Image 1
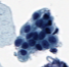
Cervical Pap test under the microscope.
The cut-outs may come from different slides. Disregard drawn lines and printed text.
Interpretation: squamous metaplasia.
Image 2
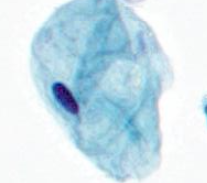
Interpretation: superficial squamous cell(s).
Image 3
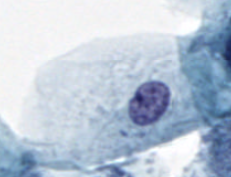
This shows intermediate squamous cell(s).
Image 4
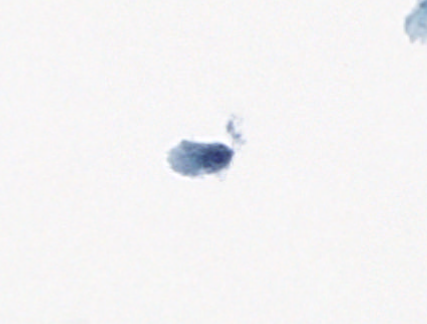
Interpretation: Trichomonas vaginalis.
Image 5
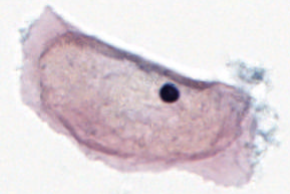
Interpretation: superficial squamous cell(s).
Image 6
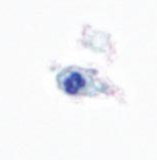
The finding here is polymorphonuclear neutrophil(s).
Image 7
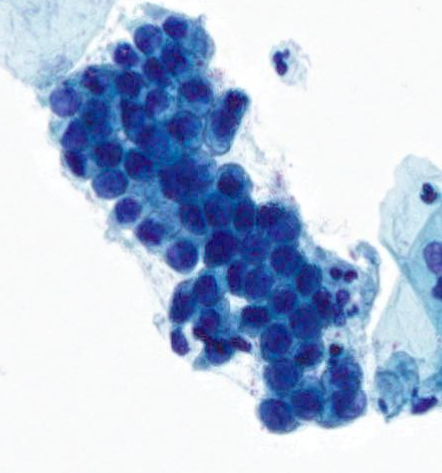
Interpretation: endocervical cell(s).
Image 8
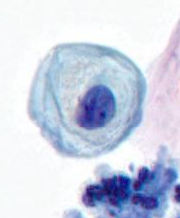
Interpretation: ASC-US.